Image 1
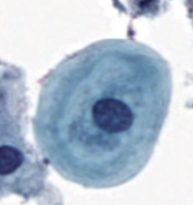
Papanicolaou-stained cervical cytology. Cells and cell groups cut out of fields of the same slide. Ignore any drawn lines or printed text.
Squamous metaplasia. Category: non-neoplastic finding.
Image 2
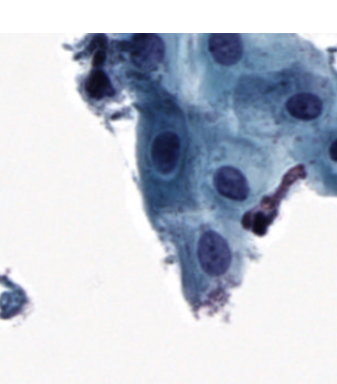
The finding here is squamous metaplasia.
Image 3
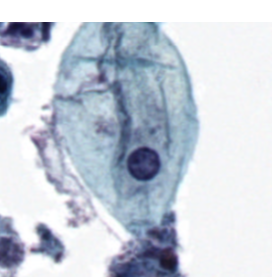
This shows intermediate squamous cell(s).